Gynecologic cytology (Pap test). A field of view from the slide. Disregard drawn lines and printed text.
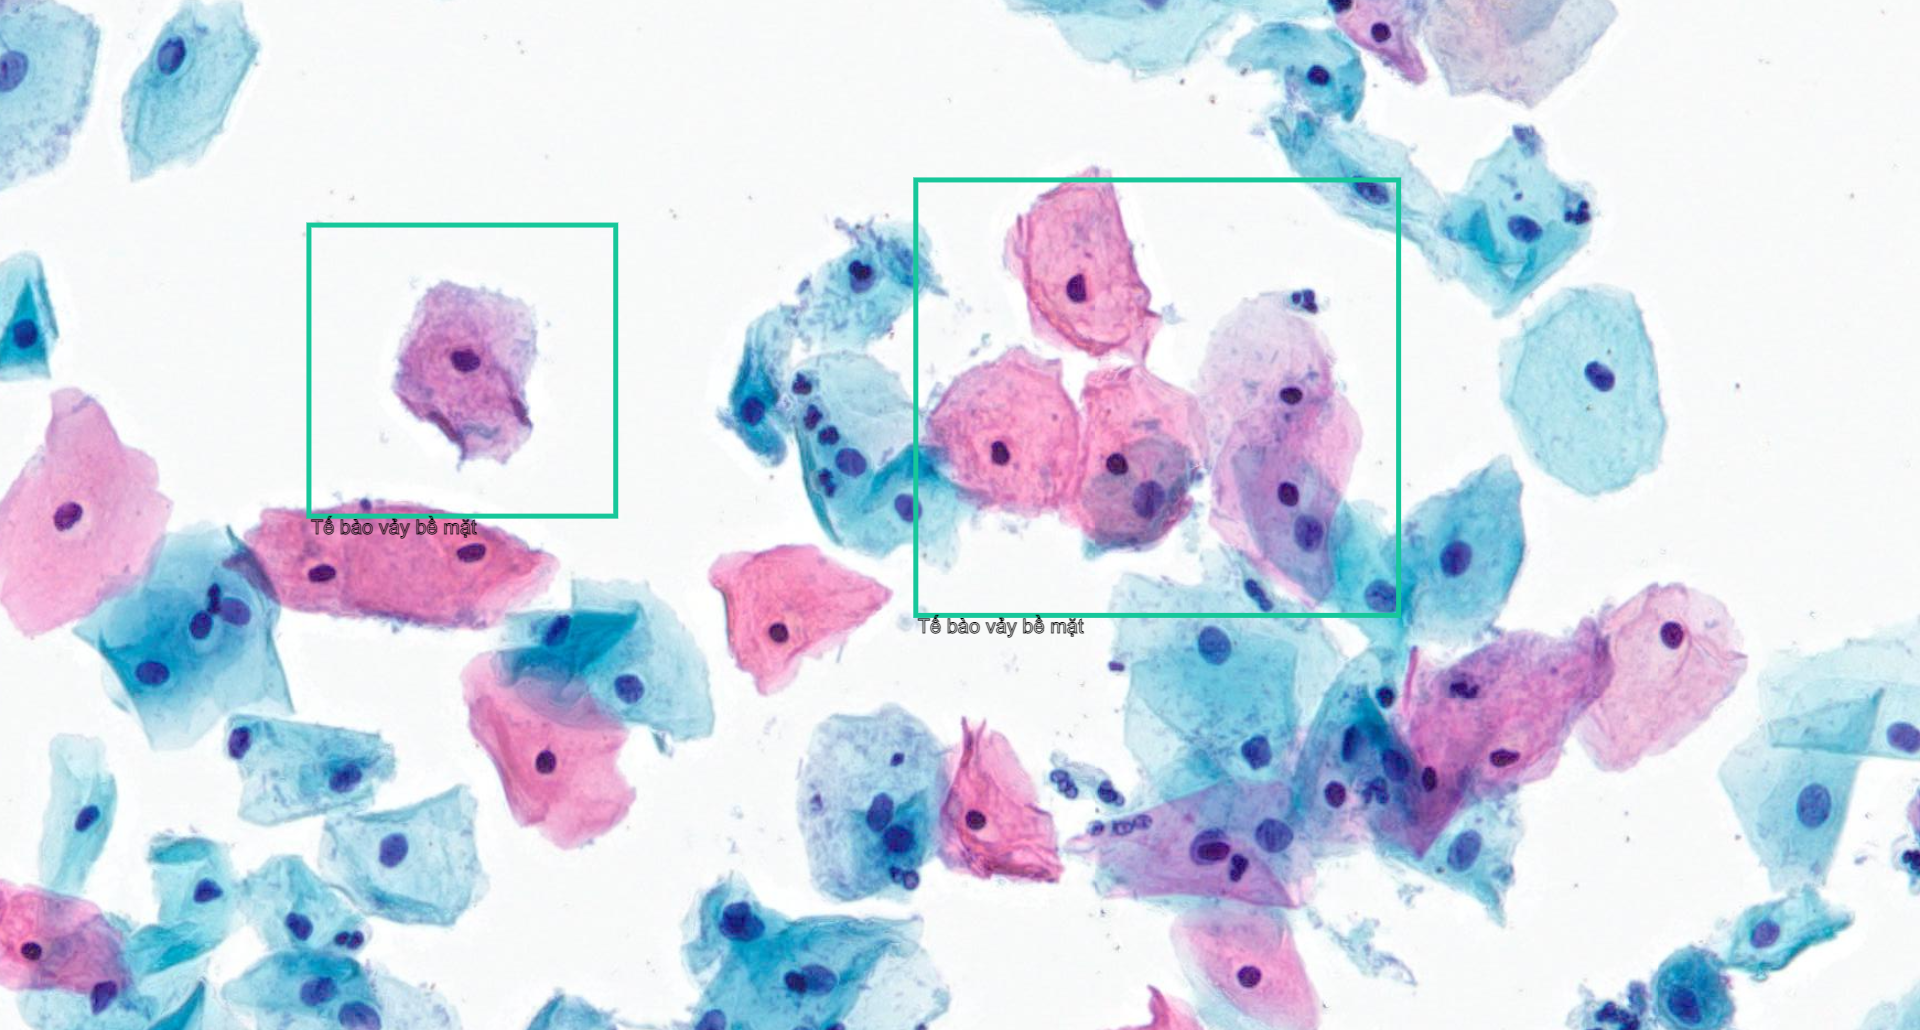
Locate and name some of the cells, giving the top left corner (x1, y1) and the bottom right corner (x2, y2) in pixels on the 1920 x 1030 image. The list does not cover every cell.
1. Superficial squamous cell(s): x1=309, y1=225, x2=616, y2=516
2. Gardnerella vaginalis (shift in flora suggestive of bacterial vaginosis): x1=382, y1=272, x2=575, y2=463
3. Superficial squamous cell(s): x1=424, y1=651, x2=652, y2=882
4. Superficial squamous cell(s): x1=670, y1=507, x2=920, y2=739
5. Superficial squamous cell(s): x1=675, y1=546, x2=886, y2=694
6. Superficial squamous cell(s): x1=904, y1=723, x2=1095, y2=887
7. Superficial squamous cell(s): x1=945, y1=160, x2=1227, y2=381
8. Superficial squamous cell(s): x1=967, y1=180, x2=1191, y2=358
9. Superficial squamous cell(s): x1=1569, y1=574, x2=1759, y2=762
10. Squamous metaplasia: x1=1606, y1=897, x2=1764, y2=1030